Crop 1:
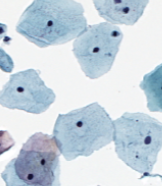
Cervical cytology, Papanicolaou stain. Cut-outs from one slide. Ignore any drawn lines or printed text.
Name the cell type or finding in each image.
Superficial squamous cell(s).
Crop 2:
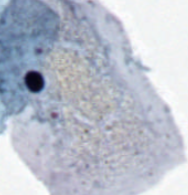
Superficial squamous cell(s).
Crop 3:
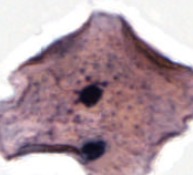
Read as superficial squamous cell(s).
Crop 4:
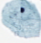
Interpretation: superficial squamous cell(s).
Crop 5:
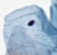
This shows superficial squamous cell(s).
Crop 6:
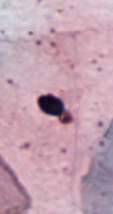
Seen here: superficial squamous cell(s) (category: normal cellular component).
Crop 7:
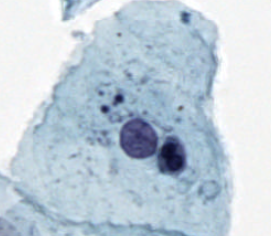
Intermediate squamous cell(s). Category: normal cellular component.
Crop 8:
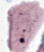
Seen here: superficial squamous cell(s) (category: normal cellular component).